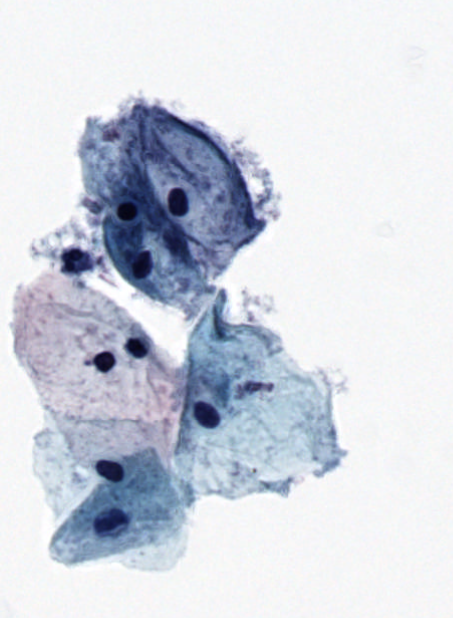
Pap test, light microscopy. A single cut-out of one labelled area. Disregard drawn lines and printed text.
Seen here: intermediate squamous cell(s) (category: normal cellular component).